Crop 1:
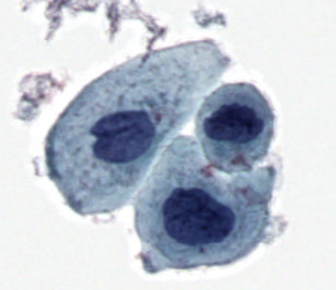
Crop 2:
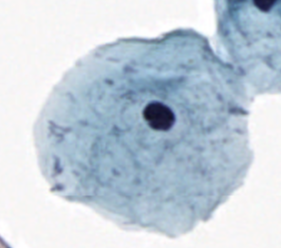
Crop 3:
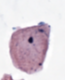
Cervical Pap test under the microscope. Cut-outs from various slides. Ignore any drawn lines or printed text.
{"crop_1": "ASC-H", "crop_2": "superficial squamous cell(s)", "crop_3": "superficial squamous cell(s)"}